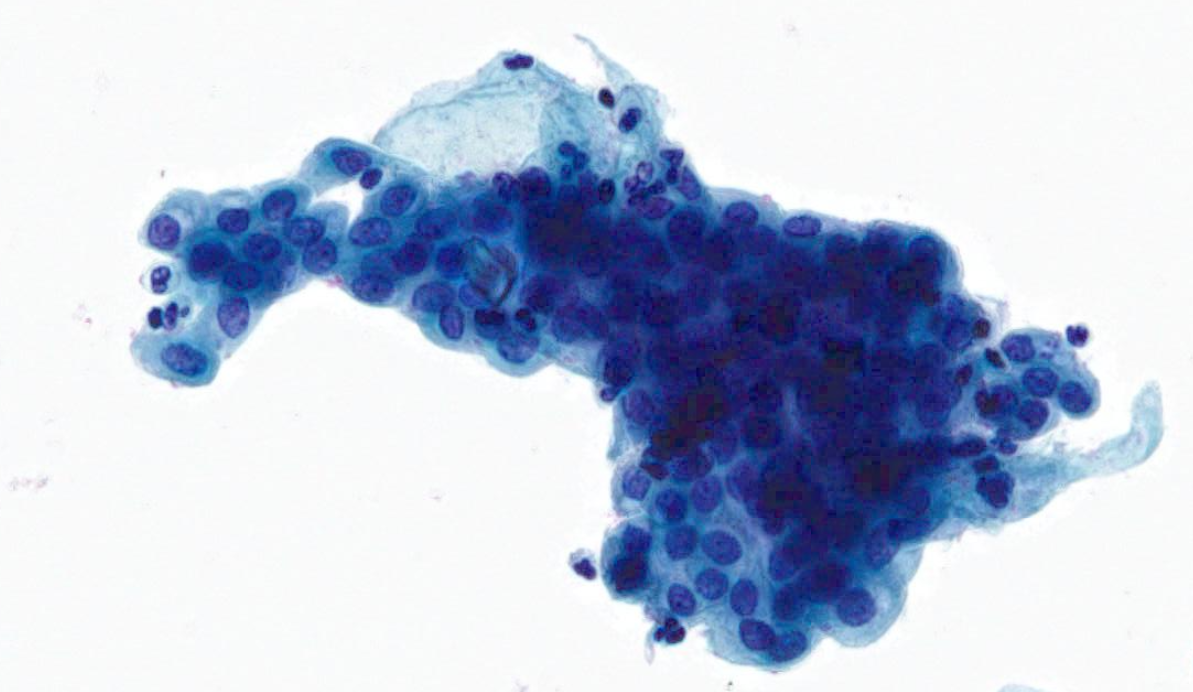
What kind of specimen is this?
Gynecologic cytology (Pap test).
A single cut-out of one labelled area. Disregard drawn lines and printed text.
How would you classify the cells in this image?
The finding here is squamous metaplasia.